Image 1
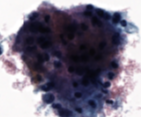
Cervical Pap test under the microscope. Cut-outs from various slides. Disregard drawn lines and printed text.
Finding: Gardnerella vaginalis
Category: organism
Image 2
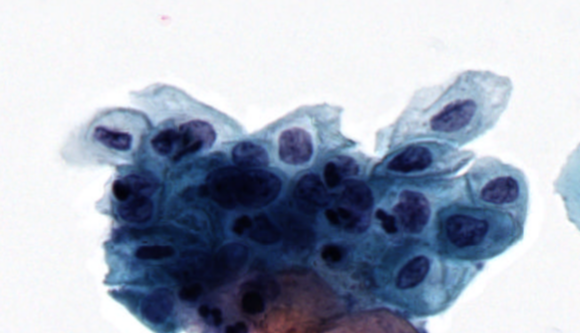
Finding: LSIL
Category: epithelial cell abnormality, squamous
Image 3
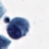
Finding: ASC-H
Category: epithelial cell abnormality, squamous
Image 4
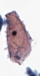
Finding: superficial squamous cell(s)
Category: normal cellular component
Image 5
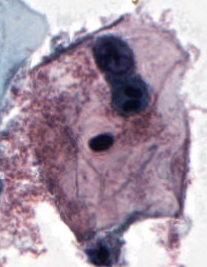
Finding: superficial squamous cell(s)
Category: normal cellular component
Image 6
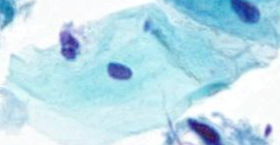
Finding: intermediate squamous cell(s)
Category: normal cellular component
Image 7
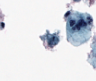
Finding: Trichomonas vaginalis
Category: organism
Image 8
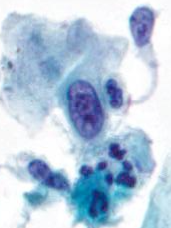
Finding: cell(s) infected with herpes simplex virus (HSV)
Category: organism